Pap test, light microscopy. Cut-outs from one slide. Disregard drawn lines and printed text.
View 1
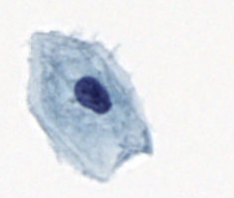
{"finding": "intermediate squamous cell(s)", "category": "normal cellular component"}
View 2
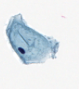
{"finding": "superficial squamous cell(s)", "category": "normal cellular component"}
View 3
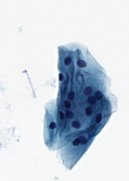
{"finding": "intermediate squamous cell(s)", "category": "normal cellular component"}